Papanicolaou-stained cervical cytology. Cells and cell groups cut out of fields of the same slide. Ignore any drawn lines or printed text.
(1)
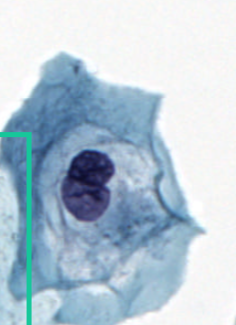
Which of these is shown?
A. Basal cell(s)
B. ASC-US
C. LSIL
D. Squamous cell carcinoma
C. LSIL
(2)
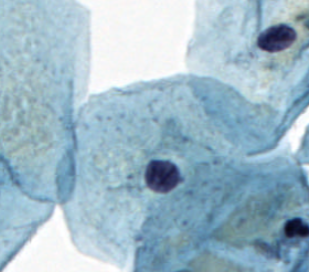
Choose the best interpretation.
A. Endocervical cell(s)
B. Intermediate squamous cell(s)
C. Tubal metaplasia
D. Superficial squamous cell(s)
B. Intermediate squamous cell(s)
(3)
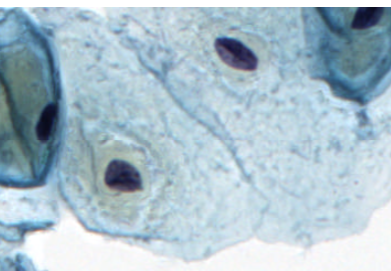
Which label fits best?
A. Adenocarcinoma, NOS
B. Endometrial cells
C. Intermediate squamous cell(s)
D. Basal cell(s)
C. Intermediate squamous cell(s)